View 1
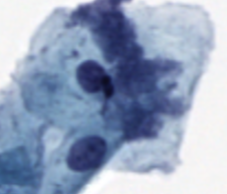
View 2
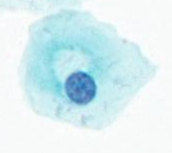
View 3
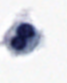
Cervical cytology, Papanicolaou stain.
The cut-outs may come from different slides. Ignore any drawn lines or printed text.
View 1: intermediate squamous cell(s)
View 2: intermediate squamous cell(s)
View 3: polymorphonuclear neutrophil(s)